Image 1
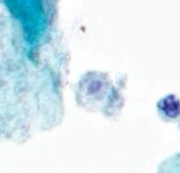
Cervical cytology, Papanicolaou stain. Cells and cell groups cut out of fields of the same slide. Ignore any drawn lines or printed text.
{"finding": "Trichomonas vaginalis", "category": "organism"}
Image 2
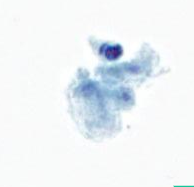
{"finding": "Trichomonas vaginalis", "category": "organism"}
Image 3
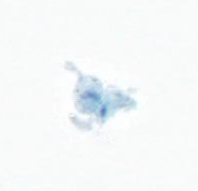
{"finding": "Trichomonas vaginalis", "category": "organism"}
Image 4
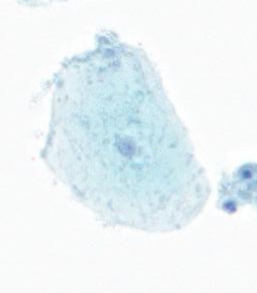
{"finding": "superficial squamous cell(s)", "category": "normal cellular component"}
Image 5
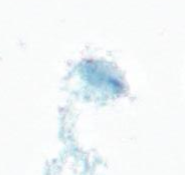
{"finding": "Trichomonas vaginalis", "category": "organism"}
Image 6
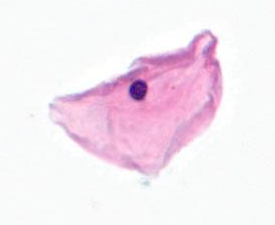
{"finding": "superficial squamous cell(s)", "category": "normal cellular component"}